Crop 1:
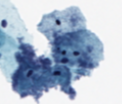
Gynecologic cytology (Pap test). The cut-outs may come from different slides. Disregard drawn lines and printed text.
The finding here is shift in flora suggestive of bacterial vaginosis.
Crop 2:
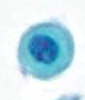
Read as atypical squamous cells, cannot exclude HSIL (ASC-H).
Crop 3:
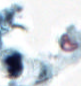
The finding here is neutrophil(s).
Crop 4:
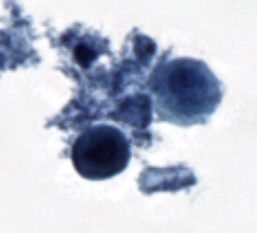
Read as parabasal cell(s).
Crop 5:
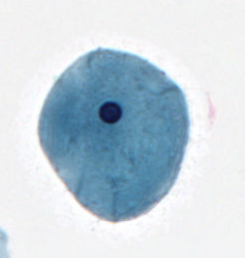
This shows superficial squamous cell(s).